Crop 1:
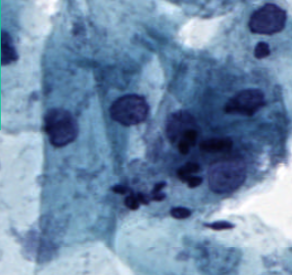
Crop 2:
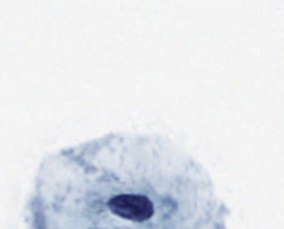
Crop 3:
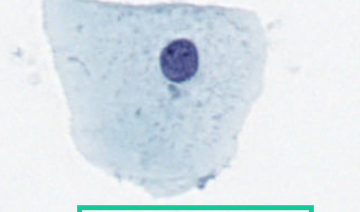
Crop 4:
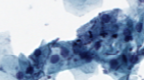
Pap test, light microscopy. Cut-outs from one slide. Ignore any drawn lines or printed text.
Crop 1: intermediate squamous cell(s)
Crop 2: intermediate squamous cell(s)
Crop 3: intermediate squamous cell(s)
Crop 4: fungal organisms morphologically consistent with Candida spp.